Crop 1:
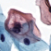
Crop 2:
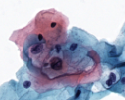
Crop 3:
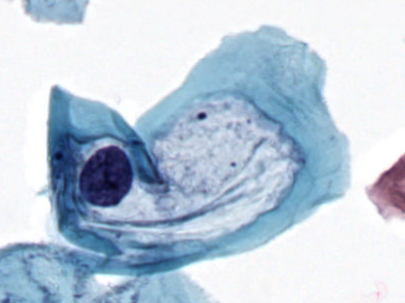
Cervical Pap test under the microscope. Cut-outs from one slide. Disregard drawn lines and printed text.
Crop 1: low-grade squamous intraepithelial lesion (LSIL)
Crop 2: low-grade squamous intraepithelial lesion (LSIL)
Crop 3: low-grade squamous intraepithelial lesion (LSIL)